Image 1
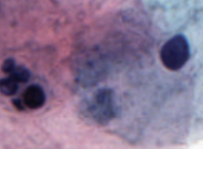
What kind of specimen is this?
Cervical cytology, Papanicolaou stain.
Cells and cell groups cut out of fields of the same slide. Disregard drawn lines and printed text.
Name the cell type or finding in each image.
The finding here is Trichomonas vaginalis.
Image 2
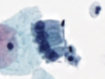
Endocervical glandular cell(s). Category: normal cellular component.
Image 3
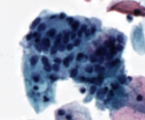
Read as endocervical glandular cell(s).
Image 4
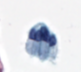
This shows endocervical glandular cell(s).